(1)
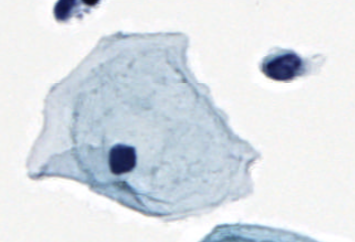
Cervical Pap test under the microscope.
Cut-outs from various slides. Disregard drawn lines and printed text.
{"finding": "superficial squamous cell(s)", "category": "normal cellular component"}
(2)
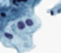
{"finding": "ASC-US", "category": "epithelial cell abnormality, squamous"}
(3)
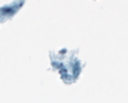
{"finding": "Trichomonas vaginalis", "category": "organism"}
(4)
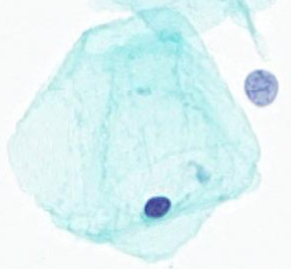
{"finding": "superficial squamous cell(s)", "category": "normal cellular component"}
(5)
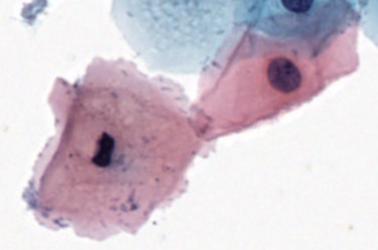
{"finding": "ASC-US", "category": "epithelial cell abnormality, squamous"}